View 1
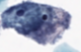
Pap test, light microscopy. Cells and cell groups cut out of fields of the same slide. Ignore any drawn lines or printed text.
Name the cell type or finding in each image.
Gardnerella vaginalis (shift in flora suggestive of bacterial vaginosis).
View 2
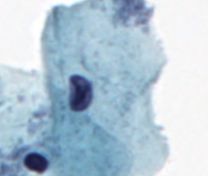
Interpretation: intermediate squamous cell(s).
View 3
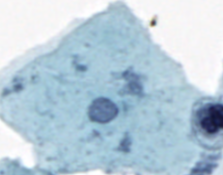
Intermediate squamous cell(s). Category: normal cellular component.
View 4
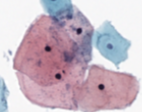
Superficial squamous cell(s). Category: normal cellular component.
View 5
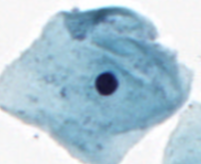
Superficial squamous cell(s).
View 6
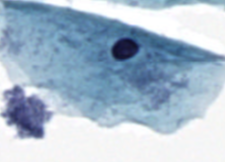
Read as superficial squamous cell(s).